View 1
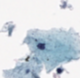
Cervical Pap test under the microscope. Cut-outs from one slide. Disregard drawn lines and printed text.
This shows intermediate squamous cell(s).
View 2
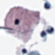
This shows superficial squamous cell(s).
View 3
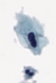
Interpretation: intermediate squamous cell(s).
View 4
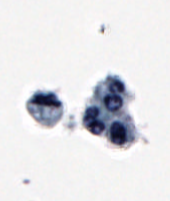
The finding here is neutrophil(s).
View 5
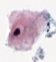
Interpretation: superficial squamous cell(s).